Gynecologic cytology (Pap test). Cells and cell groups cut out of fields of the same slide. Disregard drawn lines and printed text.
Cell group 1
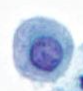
Parabasal cell(s).
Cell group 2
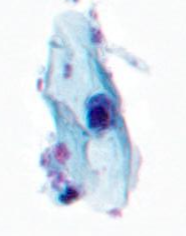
Intermediate squamous cell(s).
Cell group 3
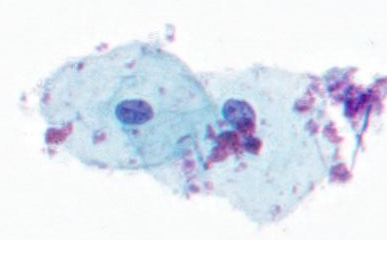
This shows intermediate squamous cell(s).
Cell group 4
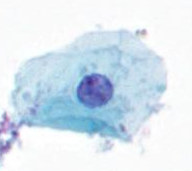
Intermediate squamous cell(s).
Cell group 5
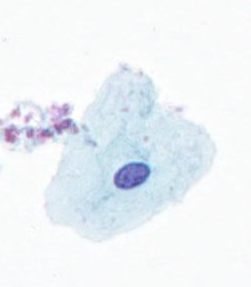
Read as intermediate squamous cell(s).
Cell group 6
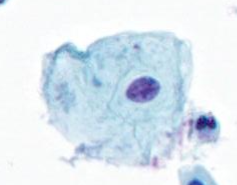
Intermediate squamous cell(s).